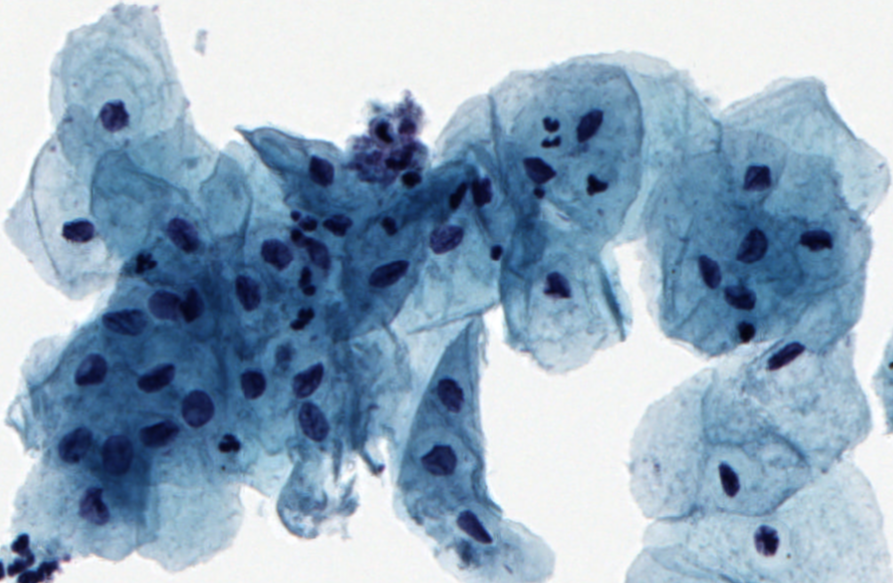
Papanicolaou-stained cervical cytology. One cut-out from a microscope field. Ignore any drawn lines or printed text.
{"finding": "squamous cell(s) with repair", "category": "non-neoplastic finding"}